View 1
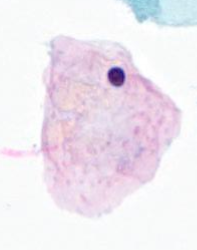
Papanicolaou-stained cervical cytology.
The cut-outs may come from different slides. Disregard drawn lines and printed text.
Finding: superficial squamous cell(s)
Category: normal cellular component
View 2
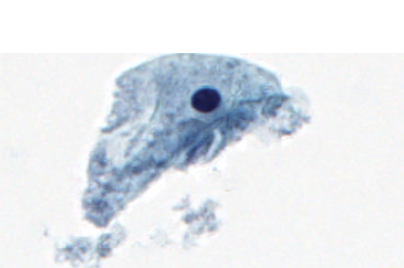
Finding: intermediate squamous cell(s)
Category: normal cellular component
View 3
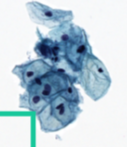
Finding: atypical squamous cells of undetermined significance (ASC-US)
Category: epithelial cell abnormality, squamous
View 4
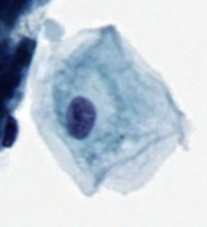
Finding: intermediate squamous cell(s)
Category: normal cellular component
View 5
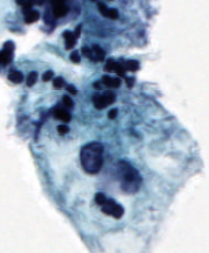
Finding: intermediate squamous cell(s)
Category: normal cellular component